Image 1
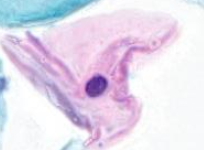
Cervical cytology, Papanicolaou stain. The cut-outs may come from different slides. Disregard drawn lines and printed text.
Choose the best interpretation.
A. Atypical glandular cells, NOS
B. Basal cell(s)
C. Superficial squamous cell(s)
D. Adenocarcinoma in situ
C. Superficial squamous cell(s)
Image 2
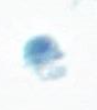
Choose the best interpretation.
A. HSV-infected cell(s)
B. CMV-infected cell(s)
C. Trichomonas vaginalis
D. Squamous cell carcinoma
C. Trichomonas vaginalis
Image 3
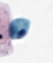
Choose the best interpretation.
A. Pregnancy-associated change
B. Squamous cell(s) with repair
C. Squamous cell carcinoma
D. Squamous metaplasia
D. Squamous metaplasia